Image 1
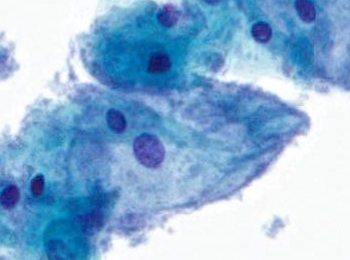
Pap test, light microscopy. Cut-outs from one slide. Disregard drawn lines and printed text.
{"finding": "Gardnerella vaginalis", "category": "organism"}
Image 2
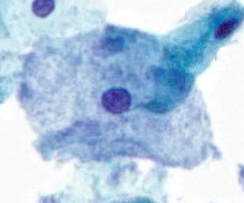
{"finding": "Gardnerella vaginalis", "category": "organism"}